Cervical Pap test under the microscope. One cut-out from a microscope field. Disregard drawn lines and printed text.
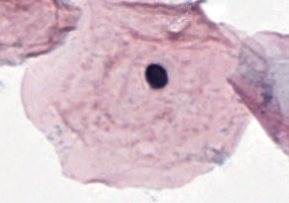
Seen here: superficial squamous cell(s) (category: normal cellular component).